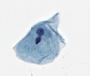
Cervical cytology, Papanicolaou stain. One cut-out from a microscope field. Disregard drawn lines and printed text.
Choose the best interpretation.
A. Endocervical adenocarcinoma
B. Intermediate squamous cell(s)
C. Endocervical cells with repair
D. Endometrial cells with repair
B. Intermediate squamous cell(s)